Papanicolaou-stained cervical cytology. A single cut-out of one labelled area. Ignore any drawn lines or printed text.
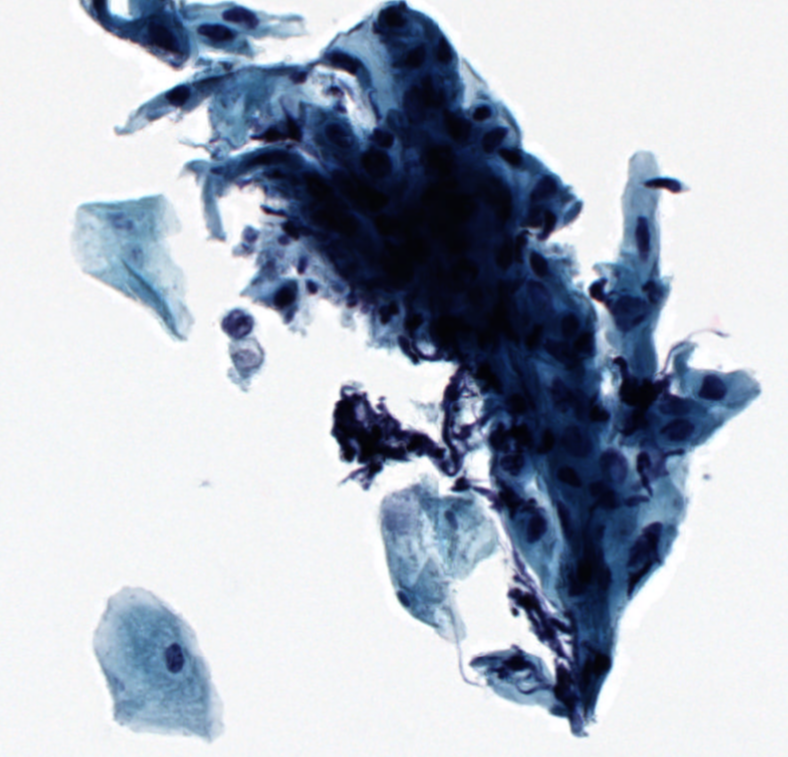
{"finding": "squamous cell(s) with repair", "category": "non-neoplastic finding"}